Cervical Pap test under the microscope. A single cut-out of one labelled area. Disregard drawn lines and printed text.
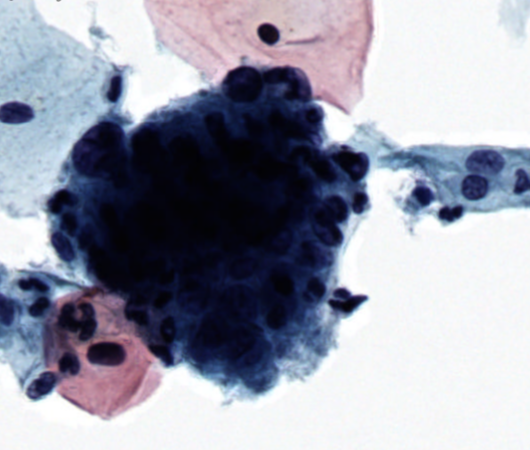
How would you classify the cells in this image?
Endocervical glandular cell(s). Category: normal cellular component.